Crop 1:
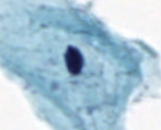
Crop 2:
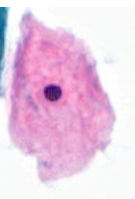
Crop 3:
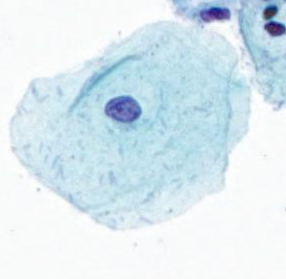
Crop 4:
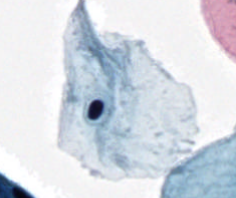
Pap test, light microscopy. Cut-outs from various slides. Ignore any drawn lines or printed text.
Crop 1: superficial squamous cell(s)
Crop 2: superficial squamous cell(s)
Crop 3: intermediate squamous cell(s)
Crop 4: superficial squamous cell(s)